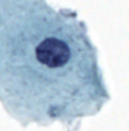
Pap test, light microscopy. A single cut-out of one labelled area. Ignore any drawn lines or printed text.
{"finding": "intermediate squamous cell(s)", "category": "normal cellular component"}